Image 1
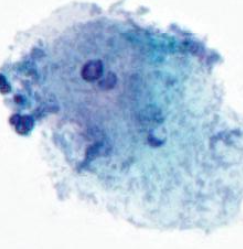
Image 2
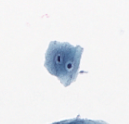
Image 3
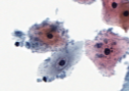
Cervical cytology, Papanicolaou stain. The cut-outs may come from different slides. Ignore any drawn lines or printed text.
Image 1: shift in flora suggestive of bacterial vaginosis
Image 2: squamous cell(s) with a perinuclear halo
Image 3: shift in flora suggestive of bacterial vaginosis